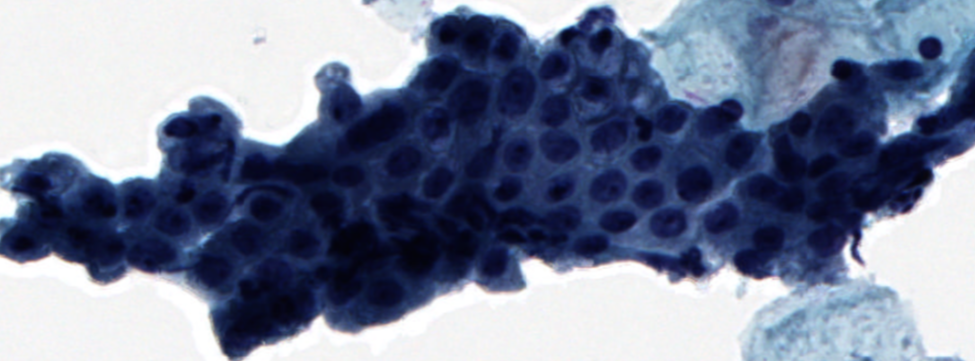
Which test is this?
Pap test, light microscopy.
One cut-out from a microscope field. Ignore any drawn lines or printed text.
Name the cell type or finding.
The finding here is endocervical glandular cell(s).